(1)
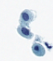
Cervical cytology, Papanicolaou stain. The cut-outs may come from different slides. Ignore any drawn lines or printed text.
{"finding": "parabasal cell(s)", "category": "normal cellular component"}
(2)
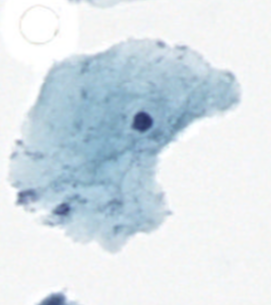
{"finding": "superficial squamous cell(s)", "category": "normal cellular component"}
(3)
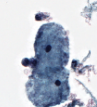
{"finding": "Gardnerella vaginalis", "category": "organism"}